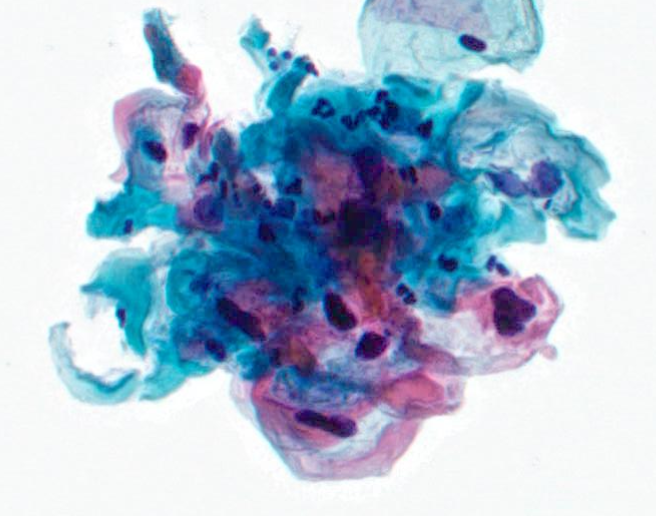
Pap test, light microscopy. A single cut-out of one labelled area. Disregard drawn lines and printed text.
The finding here is LSIL.